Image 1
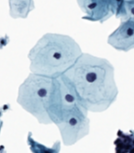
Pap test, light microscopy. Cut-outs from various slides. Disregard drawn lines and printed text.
The finding here is intermediate squamous cell(s).
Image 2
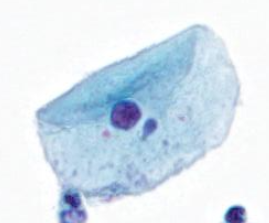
Seen here: intermediate squamous cell(s) (category: normal cellular component).
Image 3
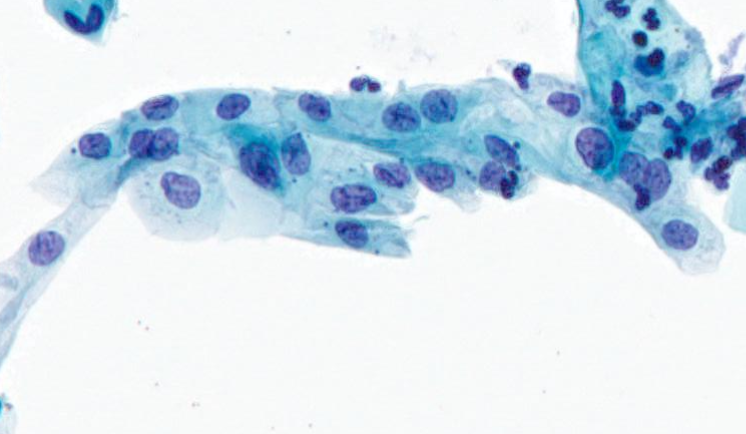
Read as atypical squamous cells, cannot exclude HSIL (ASC-H).